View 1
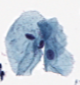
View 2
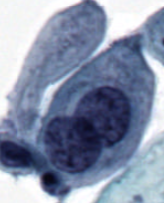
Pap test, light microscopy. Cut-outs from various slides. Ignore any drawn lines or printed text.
View 1: intermediate squamous cell(s)
View 2: high-grade squamous intraepithelial lesion (HSIL)